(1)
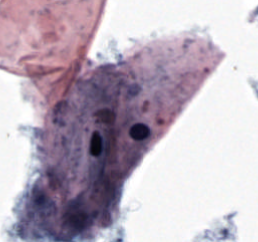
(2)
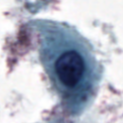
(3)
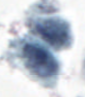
Papanicolaou-stained cervical cytology.
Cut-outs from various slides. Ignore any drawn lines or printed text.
Image 1: superficial squamous cell(s)
Image 2: squamous metaplasia
Image 3: Trichomonas vaginalis